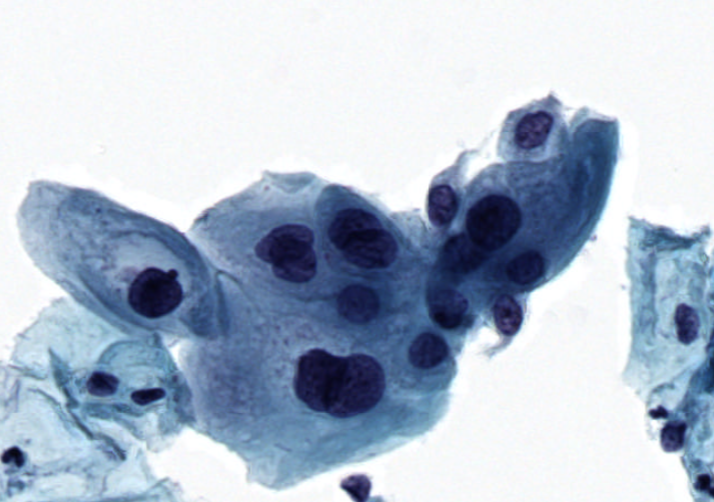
Cervical cytology, Papanicolaou stain.
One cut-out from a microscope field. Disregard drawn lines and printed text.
{"finding": "ASC-US", "category": "epithelial cell abnormality, squamous"}